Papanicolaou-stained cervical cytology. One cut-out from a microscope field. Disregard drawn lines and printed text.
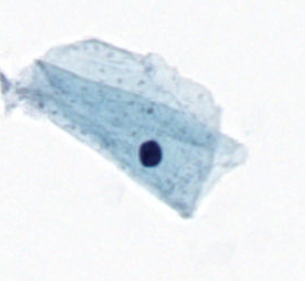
Seen here: superficial squamous cell(s) (category: normal cellular component).